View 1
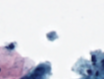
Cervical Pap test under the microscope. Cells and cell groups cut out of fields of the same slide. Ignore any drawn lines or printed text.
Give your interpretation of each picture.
Trichomonas vaginalis. Category: organism.
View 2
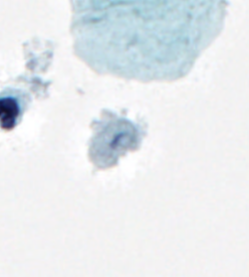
Interpretation: Trichomonas vaginalis.
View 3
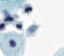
Trichomonas vaginalis.